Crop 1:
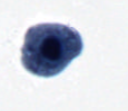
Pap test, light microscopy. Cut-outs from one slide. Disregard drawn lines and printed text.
This shows parabasal cell(s).
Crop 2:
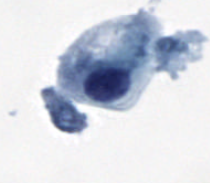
This shows parabasal cell(s).
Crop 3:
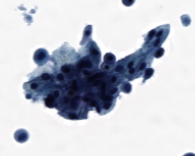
Seen here: parabasal cell(s) (category: normal cellular component).
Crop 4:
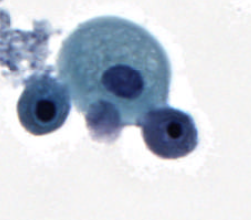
Parabasal cell(s).
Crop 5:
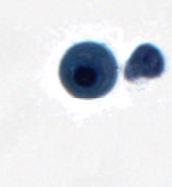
This shows basal cell(s).
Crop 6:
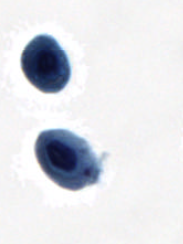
Parabasal cell(s).
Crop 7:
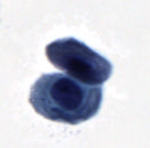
Parabasal cell(s).
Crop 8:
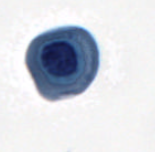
This shows parabasal cell(s).